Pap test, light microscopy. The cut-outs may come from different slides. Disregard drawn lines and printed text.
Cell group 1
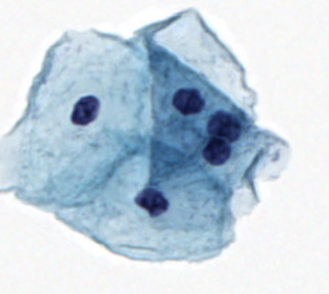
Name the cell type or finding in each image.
Intermediate squamous cell(s).
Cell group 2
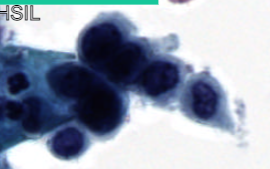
The finding here is high-grade squamous intraepithelial lesion (HSIL).
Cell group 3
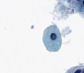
Read as parabasal cell(s).
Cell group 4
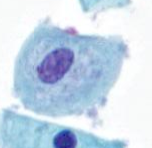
Read as squamous metaplasia.
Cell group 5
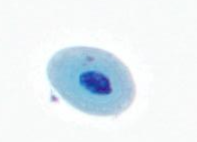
Seen here: squamous metaplasia (category: non-neoplastic finding).
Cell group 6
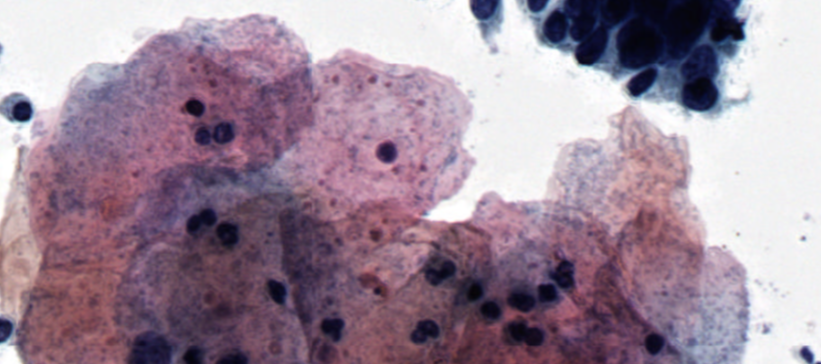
Interpretation: superficial squamous cell(s).